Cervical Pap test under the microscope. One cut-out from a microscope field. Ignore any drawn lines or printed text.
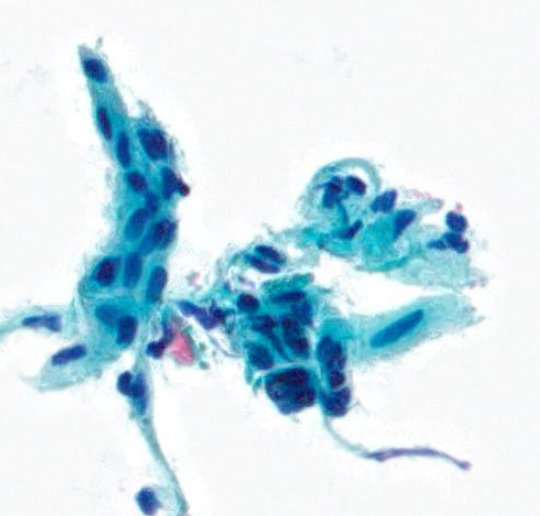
Seen here: squamous metaplasia (category: non-neoplastic finding).